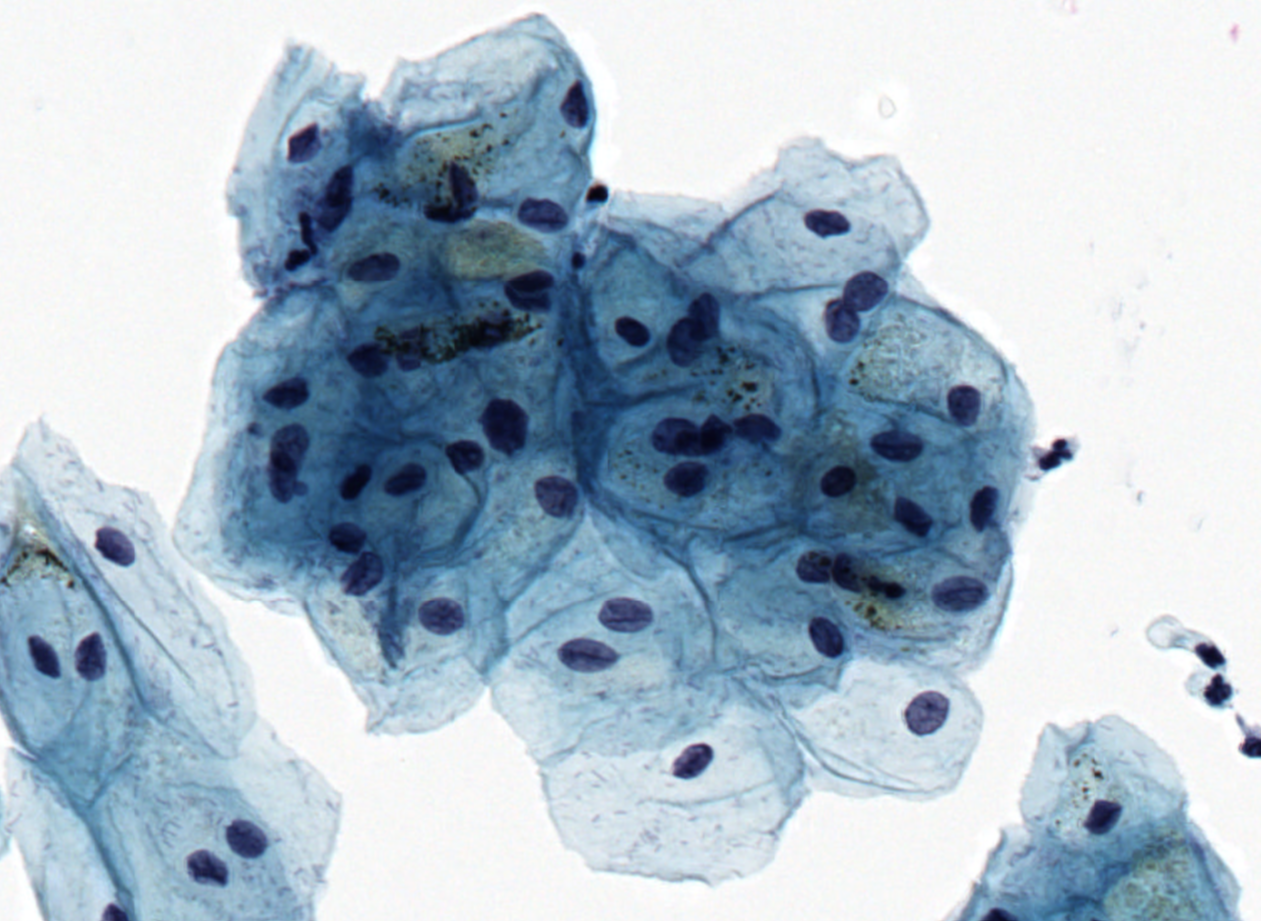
Cervical Pap test under the microscope.
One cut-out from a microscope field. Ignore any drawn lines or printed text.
{"finding": "intermediate squamous cell(s)", "category": "normal cellular component"}